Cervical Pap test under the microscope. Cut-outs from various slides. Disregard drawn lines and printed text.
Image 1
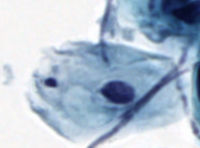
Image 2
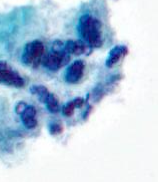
Image 1: intermediate squamous cell(s)
Image 2: polymorphonuclear neutrophil(s)